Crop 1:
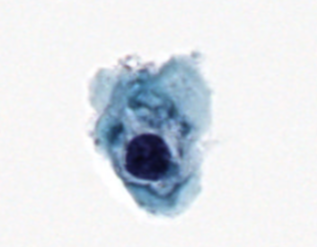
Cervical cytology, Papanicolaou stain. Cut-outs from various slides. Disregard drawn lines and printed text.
This shows LSIL.
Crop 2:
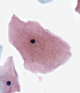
Seen here: superficial squamous cell(s) (category: normal cellular component).
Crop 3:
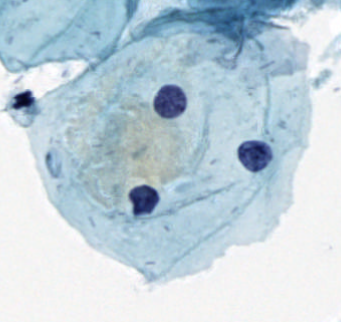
Interpretation: intermediate squamous cell(s).